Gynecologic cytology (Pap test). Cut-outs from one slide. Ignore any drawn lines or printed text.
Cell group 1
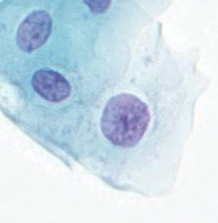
The finding here is intermediate squamous cell(s).
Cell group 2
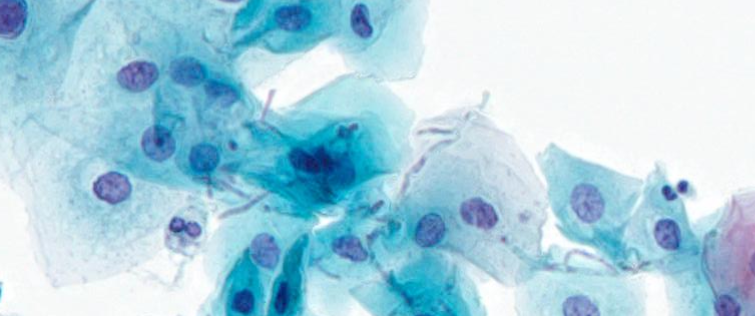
Candida spp.
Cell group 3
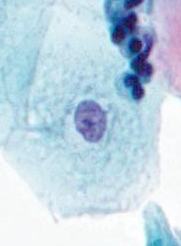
Read as intermediate squamous cell(s).
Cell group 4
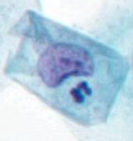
Intermediate squamous cell(s).
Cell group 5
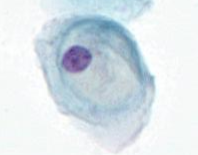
Seen here: intermediate squamous cell(s) (category: normal cellular component).